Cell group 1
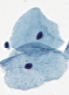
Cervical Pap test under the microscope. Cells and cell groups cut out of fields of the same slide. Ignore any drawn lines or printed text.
Finding: superficial squamous cell(s)
Category: normal cellular component
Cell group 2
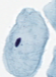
Finding: superficial squamous cell(s)
Category: normal cellular component
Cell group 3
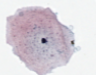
Finding: superficial squamous cell(s)
Category: normal cellular component
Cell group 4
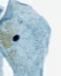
Finding: superficial squamous cell(s)
Category: normal cellular component
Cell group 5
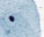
Finding: superficial squamous cell(s)
Category: normal cellular component